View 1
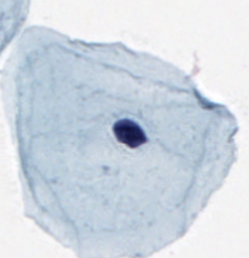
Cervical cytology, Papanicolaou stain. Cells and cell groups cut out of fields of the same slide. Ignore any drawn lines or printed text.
Finding: intermediate squamous cell(s)
Category: normal cellular component
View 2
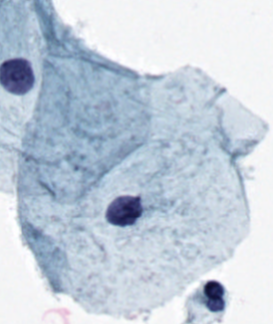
Finding: intermediate squamous cell(s)
Category: normal cellular component
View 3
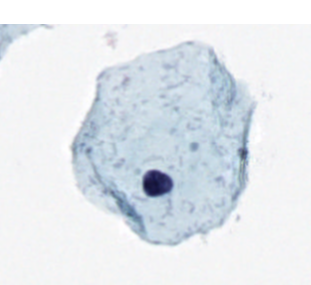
Finding: intermediate squamous cell(s)
Category: normal cellular component